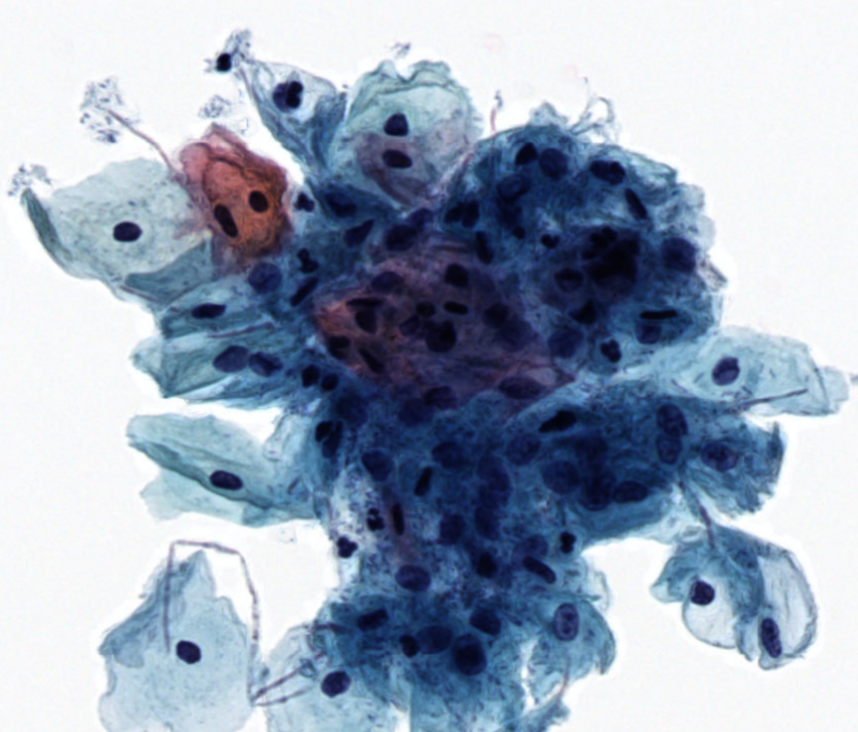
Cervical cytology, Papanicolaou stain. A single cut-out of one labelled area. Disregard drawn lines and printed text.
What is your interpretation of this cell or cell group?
This shows fungal organisms morphologically consistent with Candida spp.